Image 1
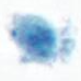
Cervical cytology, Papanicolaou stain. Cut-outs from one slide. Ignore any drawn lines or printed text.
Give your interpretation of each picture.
The finding here is Trichomonas vaginalis.
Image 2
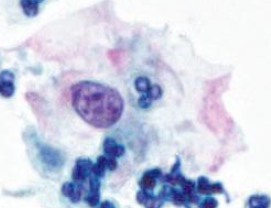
This shows ASC-US.
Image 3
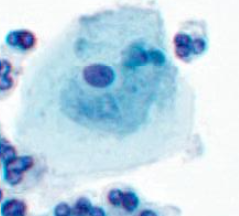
The finding here is intermediate squamous cell(s).
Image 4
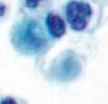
Interpretation: Trichomonas vaginalis.
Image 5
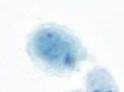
Read as Trichomonas vaginalis.